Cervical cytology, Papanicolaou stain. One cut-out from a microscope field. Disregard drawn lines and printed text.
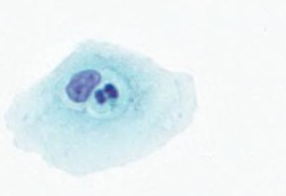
{"finding": "intermediate squamous cell(s)", "category": "normal cellular component"}